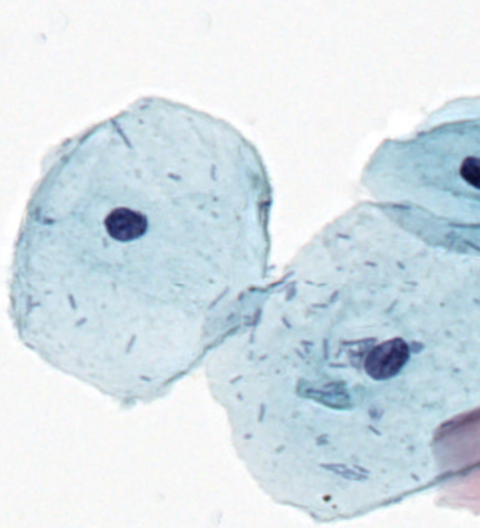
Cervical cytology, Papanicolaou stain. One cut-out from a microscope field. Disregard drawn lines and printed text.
Interpretation: intermediate squamous cell(s).